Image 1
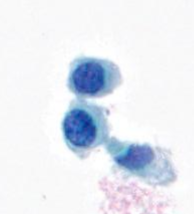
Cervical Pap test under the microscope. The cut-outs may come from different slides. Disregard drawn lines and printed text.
HSIL.
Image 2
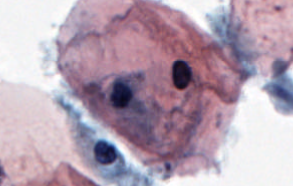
Interpretation: superficial squamous cell(s).